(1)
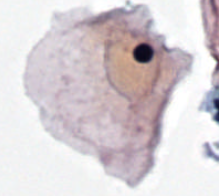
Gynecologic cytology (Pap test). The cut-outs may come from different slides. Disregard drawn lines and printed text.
Finding: superficial squamous cell(s)
Category: normal cellular component
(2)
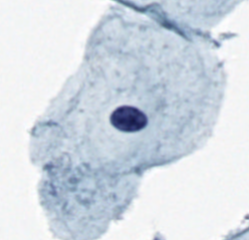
Finding: superficial squamous cell(s)
Category: normal cellular component
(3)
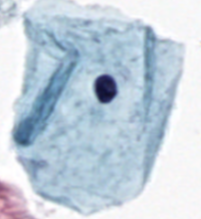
Finding: superficial squamous cell(s)
Category: normal cellular component
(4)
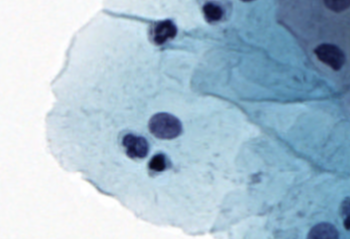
Finding: intermediate squamous cell(s)
Category: normal cellular component
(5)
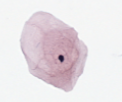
Finding: superficial squamous cell(s)
Category: normal cellular component